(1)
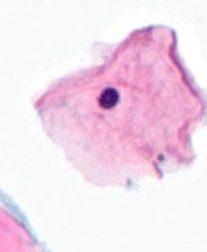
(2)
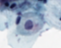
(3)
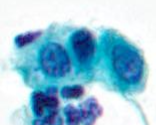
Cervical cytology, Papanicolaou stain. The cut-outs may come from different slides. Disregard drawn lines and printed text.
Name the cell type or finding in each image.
Image 1: superficial squamous cell(s)
Image 2: parabasal cell(s)
Image 3: basal cell(s)